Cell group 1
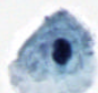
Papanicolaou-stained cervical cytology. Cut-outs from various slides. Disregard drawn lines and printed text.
{"finding": "superficial squamous cell(s)", "category": "normal cellular component"}
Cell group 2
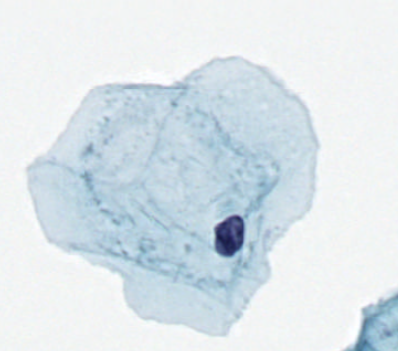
{"finding": "intermediate squamous cell(s)", "category": "normal cellular component"}
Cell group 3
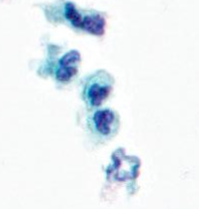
{"finding": "neutrophil(s)"}
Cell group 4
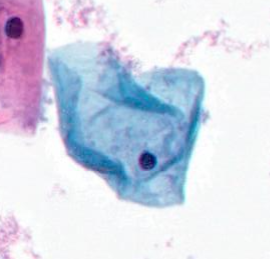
{"finding": "superficial squamous cell(s)", "category": "normal cellular component"}
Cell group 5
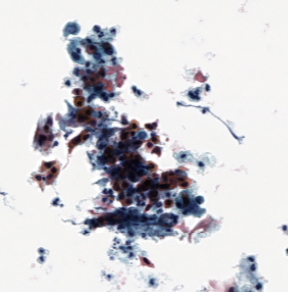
{"finding": "squamous cell carcinoma", "category": "epithelial cell abnormality, squamous"}
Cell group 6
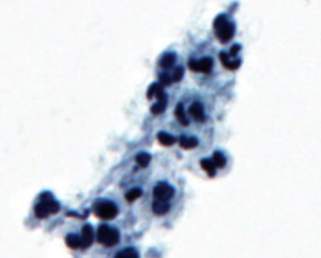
{"finding": "neutrophil(s)"}
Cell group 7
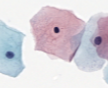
{"finding": "superficial squamous cell(s)", "category": "normal cellular component"}
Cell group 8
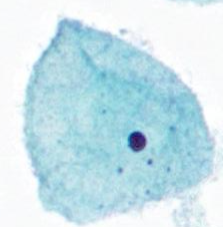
{"finding": "superficial squamous cell(s)", "category": "normal cellular component"}